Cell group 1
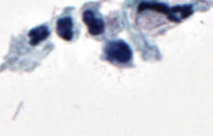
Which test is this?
Papanicolaou-stained cervical cytology.
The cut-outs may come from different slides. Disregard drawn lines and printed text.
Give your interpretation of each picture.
Neutrophil(s).
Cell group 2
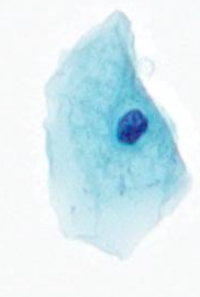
Interpretation: intermediate squamous cell(s).
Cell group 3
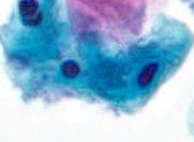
Superficial squamous cell(s).
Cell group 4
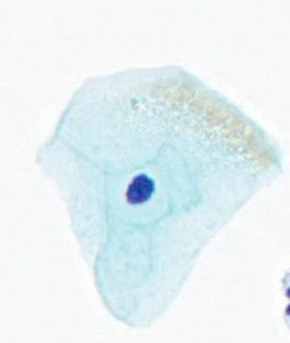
Read as superficial squamous cell(s).
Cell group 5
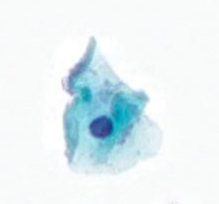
Seen here: intermediate squamous cell(s) (category: normal cellular component).